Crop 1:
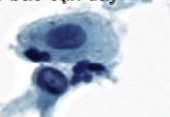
Pap test, light microscopy.
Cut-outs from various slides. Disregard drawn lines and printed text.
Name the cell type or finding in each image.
This shows parabasal cell(s).
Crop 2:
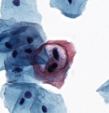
Read as LSIL.
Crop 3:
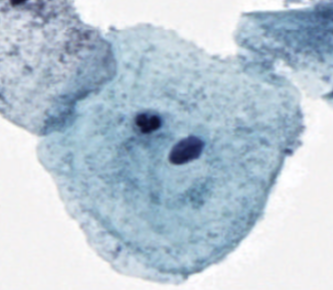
Intermediate squamous cell(s).
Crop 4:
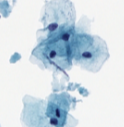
The finding here is fungal organisms morphologically consistent with Candida spp.
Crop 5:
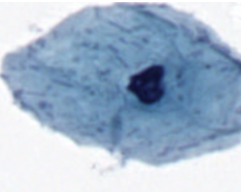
Seen here: superficial squamous cell(s) (category: normal cellular component).
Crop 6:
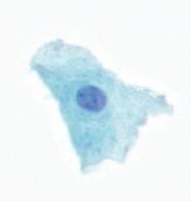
Interpretation: intermediate squamous cell(s).